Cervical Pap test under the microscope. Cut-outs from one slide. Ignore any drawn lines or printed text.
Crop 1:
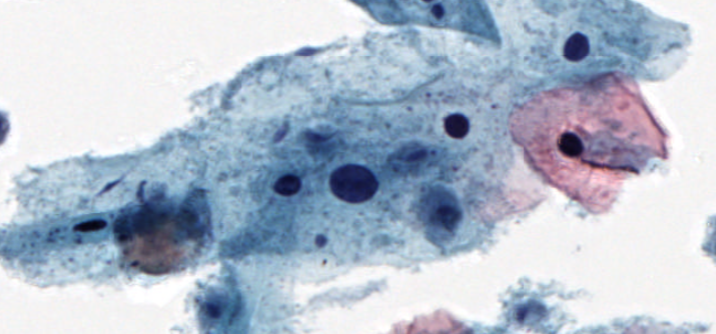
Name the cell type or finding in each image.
Interpretation: Gardnerella vaginalis (shift in flora suggestive of bacterial vaginosis).
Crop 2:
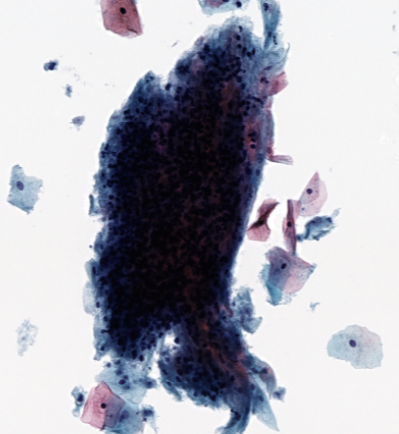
Read as neutrophil(s).
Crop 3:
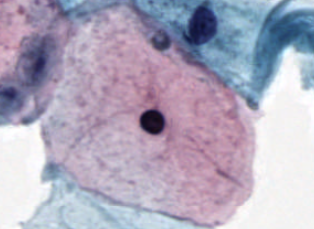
Interpretation: superficial squamous cell(s).
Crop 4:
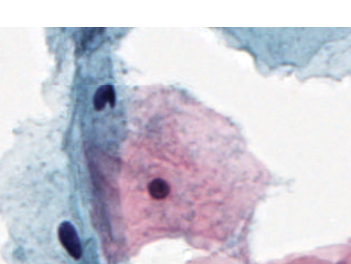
Seen here: superficial squamous cell(s) (category: normal cellular component).